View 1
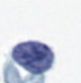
Cervical Pap test under the microscope.
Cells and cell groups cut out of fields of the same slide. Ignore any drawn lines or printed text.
This shows lymphocyte(s).
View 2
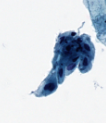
Squamous metaplasia.
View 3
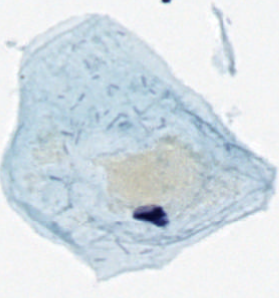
Read as superficial squamous cell(s).